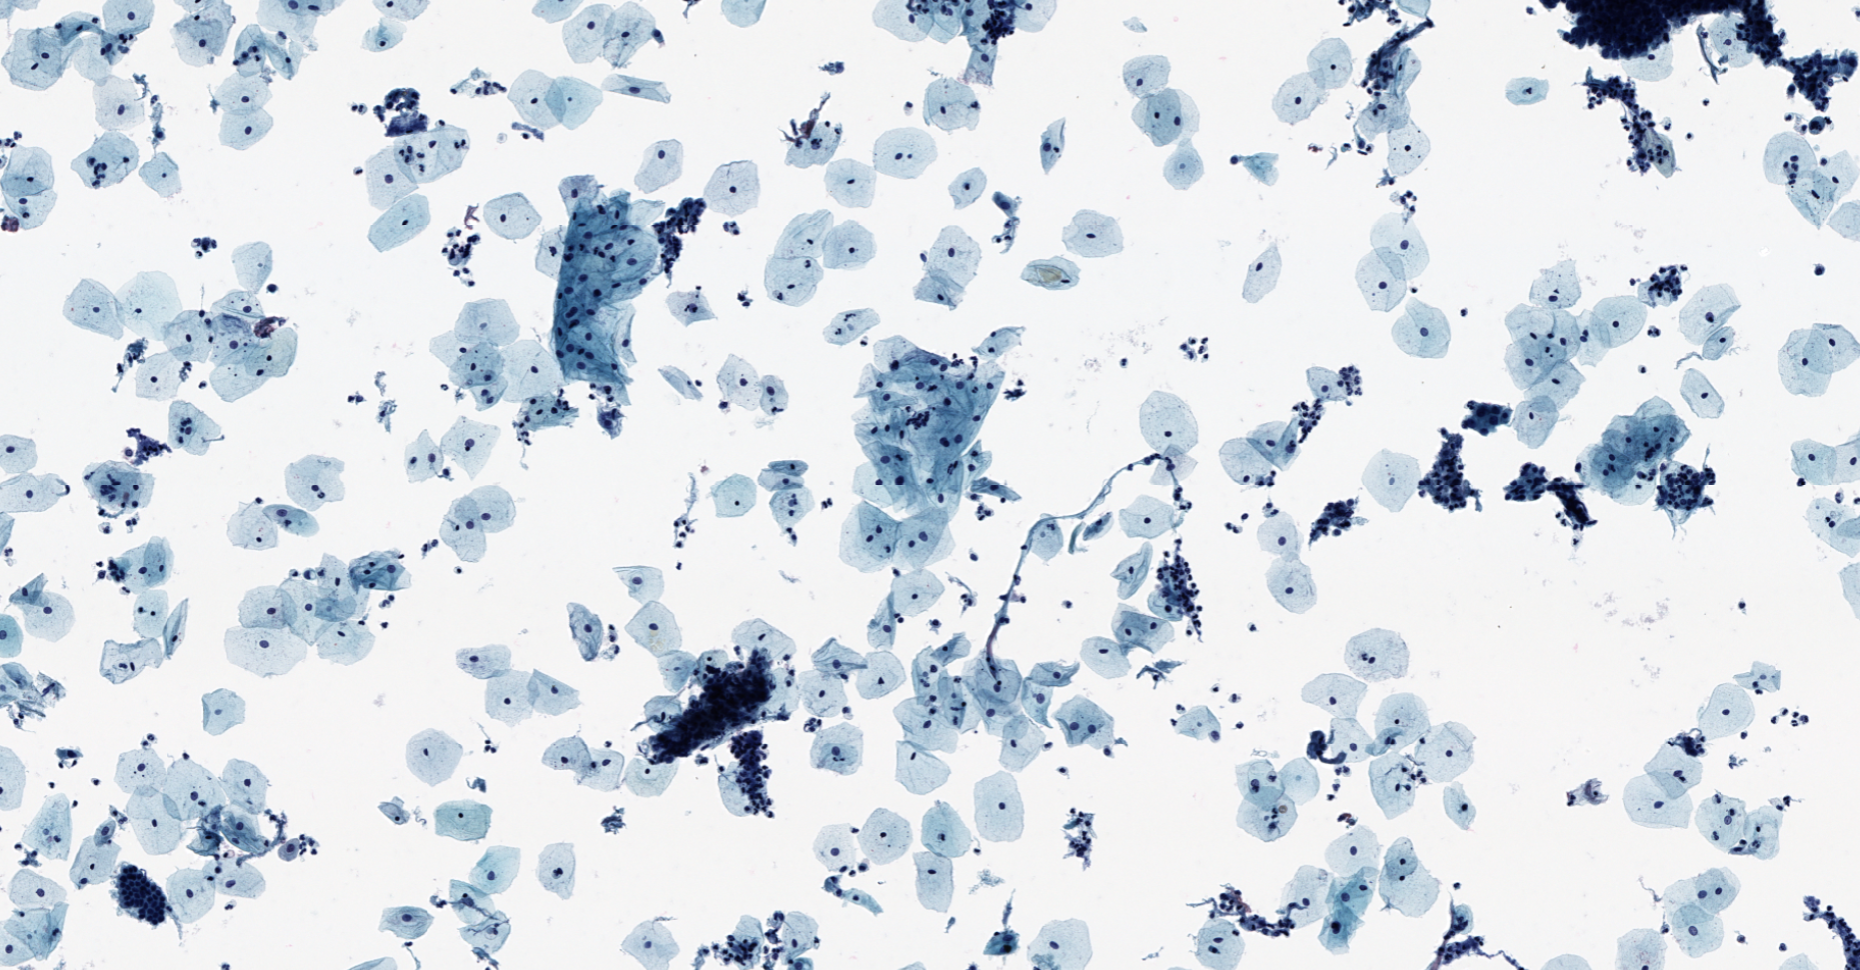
Pap test, light microscopy.
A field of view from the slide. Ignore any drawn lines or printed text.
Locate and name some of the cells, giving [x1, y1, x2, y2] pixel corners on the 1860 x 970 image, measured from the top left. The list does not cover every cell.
1. Neutrophil(s): [435, 219, 506, 293]